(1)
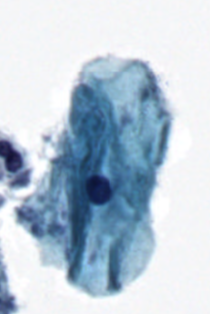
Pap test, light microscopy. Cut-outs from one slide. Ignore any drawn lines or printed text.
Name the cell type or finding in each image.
This shows superficial squamous cell(s).
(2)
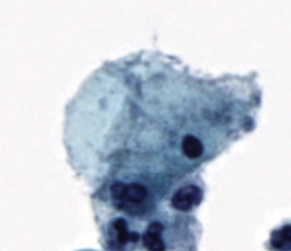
Superficial squamous cell(s). Category: normal cellular component.
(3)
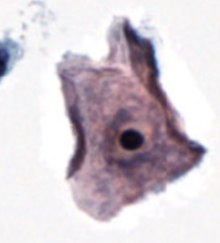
Interpretation: superficial squamous cell(s).
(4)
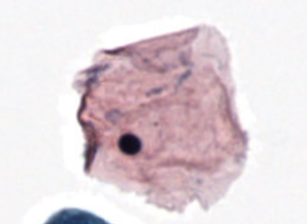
Seen here: superficial squamous cell(s) (category: normal cellular component).